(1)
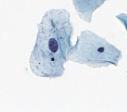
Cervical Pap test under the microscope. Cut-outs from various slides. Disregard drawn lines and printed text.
Finding: intermediate squamous cell(s)
Category: normal cellular component
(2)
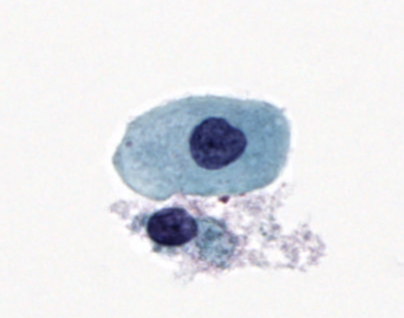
Finding: ASC-US
Category: epithelial cell abnormality, squamous
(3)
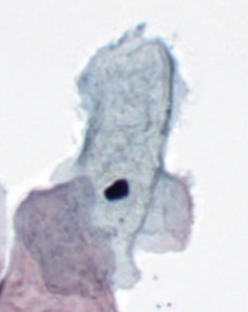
Finding: superficial squamous cell(s)
Category: normal cellular component
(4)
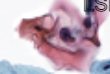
Finding: LSIL
Category: epithelial cell abnormality, squamous
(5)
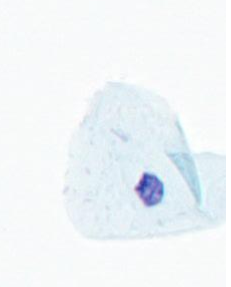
Finding: ASC-US
Category: epithelial cell abnormality, squamous